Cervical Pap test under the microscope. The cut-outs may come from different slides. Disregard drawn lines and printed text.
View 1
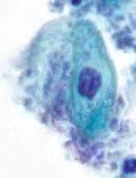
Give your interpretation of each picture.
Seen here: Gardnerella vaginalis (category: organism).
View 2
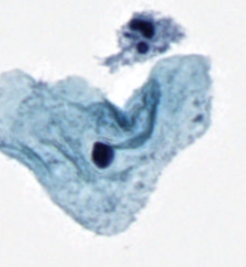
Read as superficial squamous cell(s).
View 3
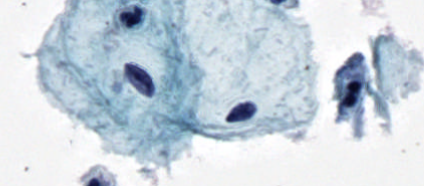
Seen here: intermediate squamous cell(s) (category: normal cellular component).
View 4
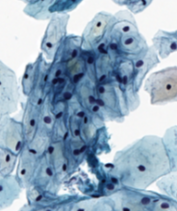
Seen here: intermediate squamous cell(s) (category: normal cellular component).
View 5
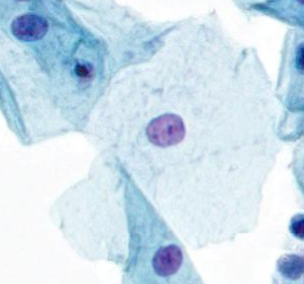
The finding here is intermediate squamous cell(s).
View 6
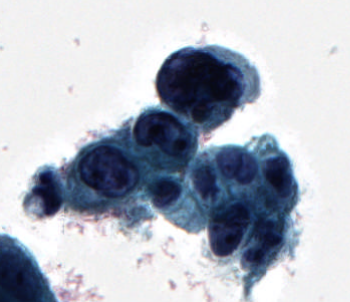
Read as high-grade squamous intraepithelial lesion (HSIL).